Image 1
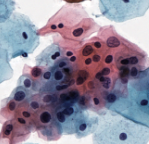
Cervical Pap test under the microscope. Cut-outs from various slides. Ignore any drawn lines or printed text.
LSIL.
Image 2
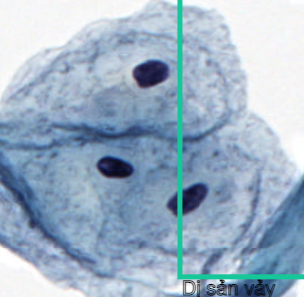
Intermediate squamous cell(s). Category: normal cellular component.
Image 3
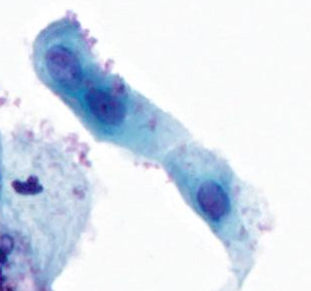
Squamous metaplasia.